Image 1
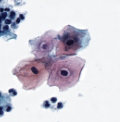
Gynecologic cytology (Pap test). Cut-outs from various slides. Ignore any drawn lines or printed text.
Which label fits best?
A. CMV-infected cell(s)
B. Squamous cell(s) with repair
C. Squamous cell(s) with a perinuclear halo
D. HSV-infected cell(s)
C. Squamous cell(s) with a perinuclear halo
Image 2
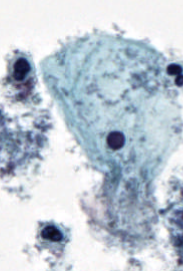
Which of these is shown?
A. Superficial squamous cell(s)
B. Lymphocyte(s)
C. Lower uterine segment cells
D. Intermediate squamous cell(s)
A. Superficial squamous cell(s)
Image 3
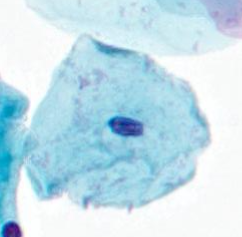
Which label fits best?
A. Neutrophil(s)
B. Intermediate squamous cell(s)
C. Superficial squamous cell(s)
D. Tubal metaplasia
B. Intermediate squamous cell(s)